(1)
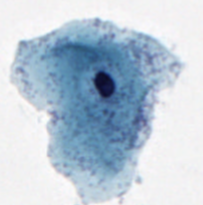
Papanicolaou-stained cervical cytology.
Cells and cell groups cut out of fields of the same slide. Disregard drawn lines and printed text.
This shows intermediate squamous cell(s).
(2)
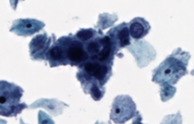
The finding here is high-grade squamous intraepithelial lesion (HSIL).
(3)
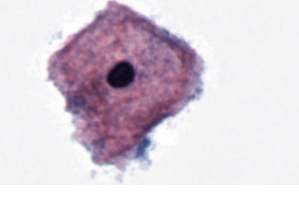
Superficial squamous cell(s).
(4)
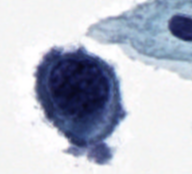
Atypical squamous cells, cannot exclude HSIL (ASC-H).
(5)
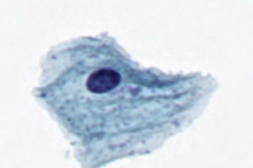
Interpretation: intermediate squamous cell(s).